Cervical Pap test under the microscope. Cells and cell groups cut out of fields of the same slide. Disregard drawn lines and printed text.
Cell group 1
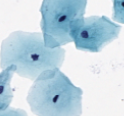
Finding: intermediate squamous cell(s)
Category: normal cellular component
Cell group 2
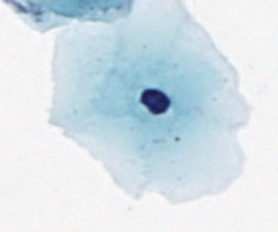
Finding: intermediate squamous cell(s)
Category: normal cellular component
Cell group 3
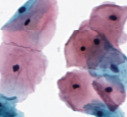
Finding: superficial squamous cell(s)
Category: normal cellular component
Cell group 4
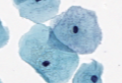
Finding: intermediate squamous cell(s)
Category: normal cellular component
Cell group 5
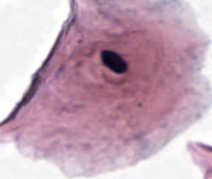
Finding: superficial squamous cell(s)
Category: normal cellular component